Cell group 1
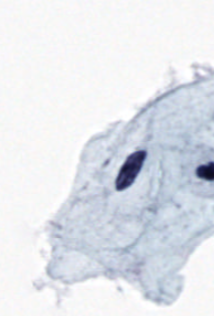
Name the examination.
Cervical Pap test under the microscope.
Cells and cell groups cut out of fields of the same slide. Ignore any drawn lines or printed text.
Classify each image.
Interpretation: intermediate squamous cell(s).
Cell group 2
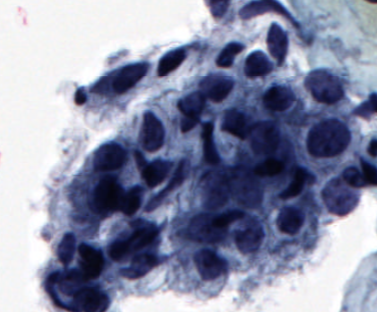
Read as ASC-H.
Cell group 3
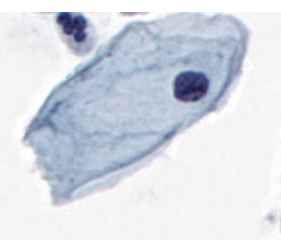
Intermediate squamous cell(s).
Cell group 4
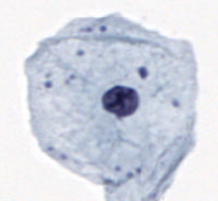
Interpretation: intermediate squamous cell(s).